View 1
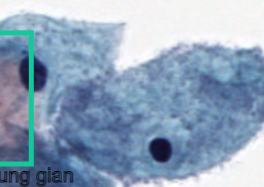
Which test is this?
Pap test, light microscopy.
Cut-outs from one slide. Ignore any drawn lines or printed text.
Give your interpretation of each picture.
Seen here: Gardnerella vaginalis (shift in flora suggestive of bacterial vaginosis) (category: organism).
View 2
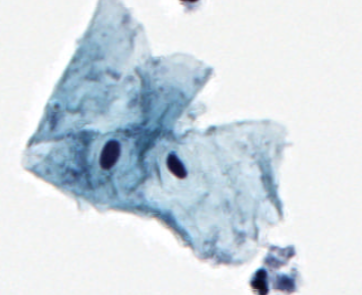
Intermediate squamous cell(s). Category: normal cellular component.
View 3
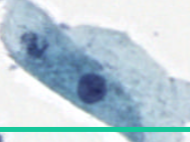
Intermediate squamous cell(s). Category: normal cellular component.
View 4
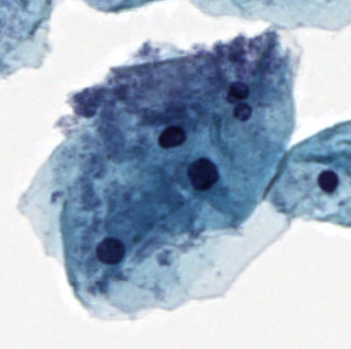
This shows intermediate squamous cell(s).
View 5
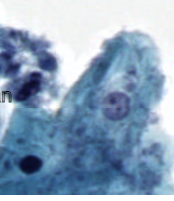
Intermediate squamous cell(s).
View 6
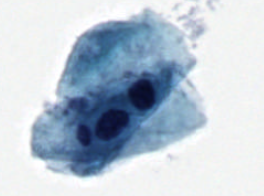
This shows intermediate squamous cell(s).
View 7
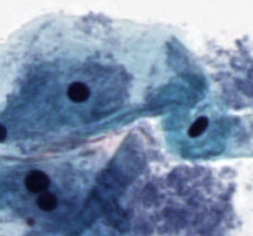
Seen here: Gardnerella vaginalis (shift in flora suggestive of bacterial vaginosis) (category: organism).
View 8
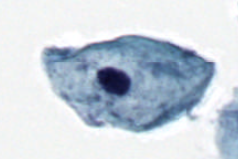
Intermediate squamous cell(s). Category: normal cellular component.